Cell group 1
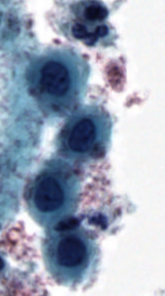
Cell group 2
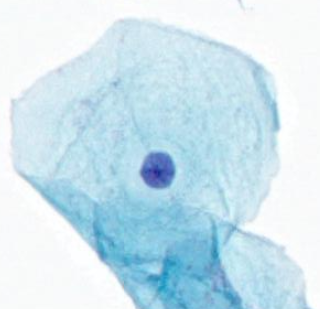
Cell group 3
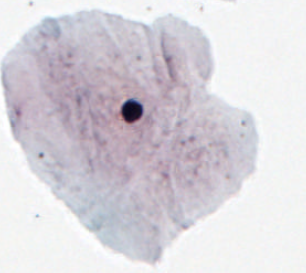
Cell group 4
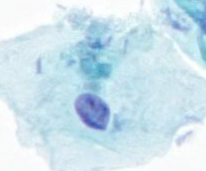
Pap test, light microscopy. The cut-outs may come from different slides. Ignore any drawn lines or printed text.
{"cell_group_1": "parabasal cell(s)", "cell_group_2": "intermediate squamous cell(s)", "cell_group_3": "superficial squamous cell(s)", "cell_group_4": "intermediate squamous cell(s)"}